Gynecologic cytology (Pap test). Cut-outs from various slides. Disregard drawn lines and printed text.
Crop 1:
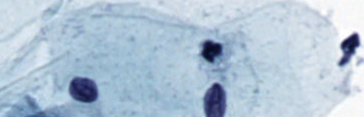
Finding: intermediate squamous cell(s)
Category: normal cellular component
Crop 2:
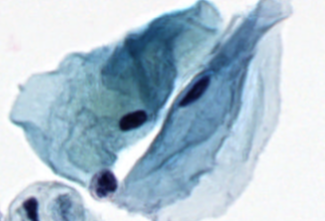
Finding: superficial squamous cell(s)
Category: normal cellular component
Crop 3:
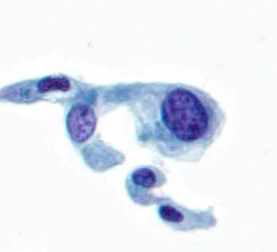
Finding: HSIL
Category: epithelial cell abnormality, squamous